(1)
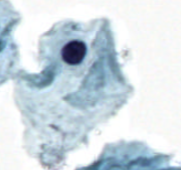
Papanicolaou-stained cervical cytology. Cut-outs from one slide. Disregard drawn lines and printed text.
Finding: superficial squamous cell(s)
Category: normal cellular component
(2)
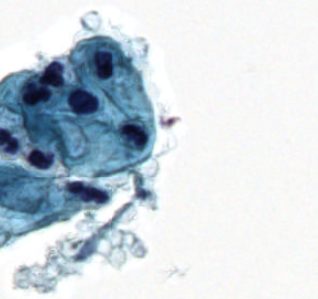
Finding: intermediate squamous cell(s)
Category: normal cellular component